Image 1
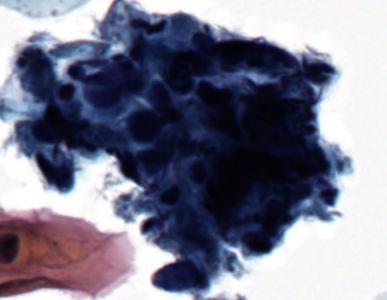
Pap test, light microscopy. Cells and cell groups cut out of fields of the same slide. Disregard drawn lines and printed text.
Finding: endocervical cell(s)
Category: normal cellular component
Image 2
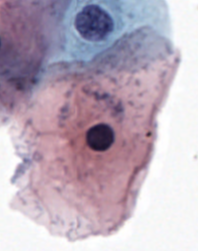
Finding: superficial squamous cell(s)
Category: normal cellular component
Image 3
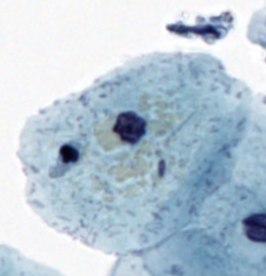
Finding: superficial squamous cell(s)
Category: normal cellular component
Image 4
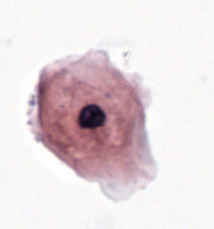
Finding: superficial squamous cell(s)
Category: normal cellular component
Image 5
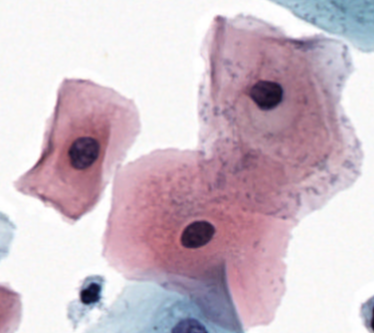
Finding: superficial squamous cell(s)
Category: normal cellular component